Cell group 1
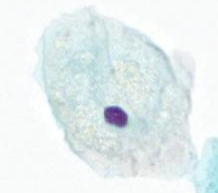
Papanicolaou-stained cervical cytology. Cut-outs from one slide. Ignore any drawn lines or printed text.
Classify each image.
Interpretation: superficial squamous cell(s).
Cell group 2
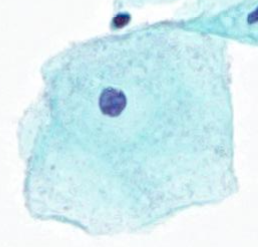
Interpretation: superficial squamous cell(s).
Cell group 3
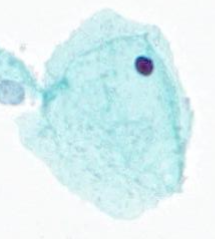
Seen here: superficial squamous cell(s) (category: normal cellular component).
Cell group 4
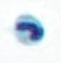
The finding here is polymorphonuclear neutrophil(s).